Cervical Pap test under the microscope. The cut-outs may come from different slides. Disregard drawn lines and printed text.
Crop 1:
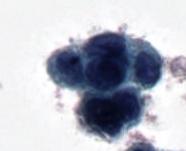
Finding: atypical glandular cells, not otherwise specified (AGC-NOS)
Category: epithelial cell abnormality, glandular
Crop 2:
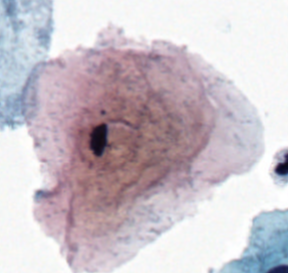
Finding: superficial squamous cell(s)
Category: normal cellular component
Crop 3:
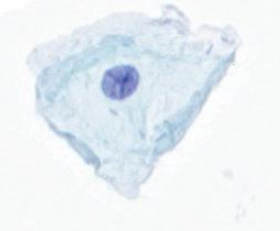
Finding: intermediate squamous cell(s)
Category: normal cellular component